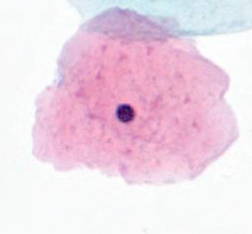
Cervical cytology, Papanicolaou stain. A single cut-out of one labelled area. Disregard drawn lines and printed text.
The finding here is superficial squamous cell(s).